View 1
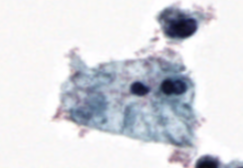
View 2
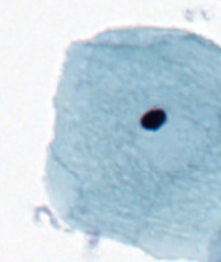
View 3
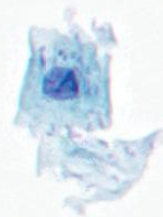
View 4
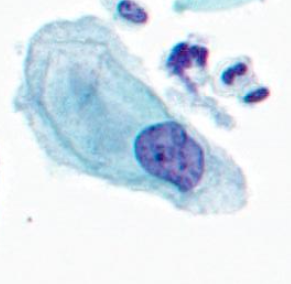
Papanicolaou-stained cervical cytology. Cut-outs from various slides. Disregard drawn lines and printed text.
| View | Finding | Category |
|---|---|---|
| 1 | superficial squamous cell(s) | normal cellular component |
| 2 | superficial squamous cell(s) | normal cellular component |
| 3 | intermediate squamous cell(s) | normal cellular component |
| 4 | low-grade squamous intraepithelial lesion (LSIL) | epithelial cell abnormality, squamous |